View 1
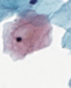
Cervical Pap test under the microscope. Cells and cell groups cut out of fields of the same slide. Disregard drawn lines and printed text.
This shows superficial squamous cell(s).
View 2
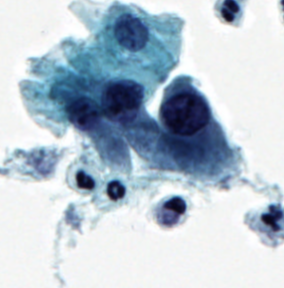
Endocervical cell(s). Category: normal cellular component.
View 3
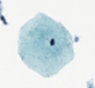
Seen here: superficial squamous cell(s) (category: normal cellular component).
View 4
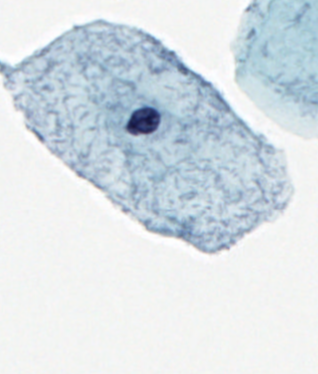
The finding here is intermediate squamous cell(s).
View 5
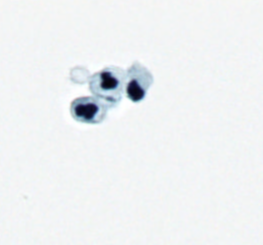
Read as neutrophil(s).
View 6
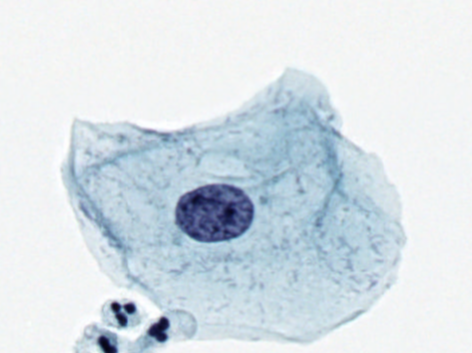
This shows intermediate squamous cell(s).